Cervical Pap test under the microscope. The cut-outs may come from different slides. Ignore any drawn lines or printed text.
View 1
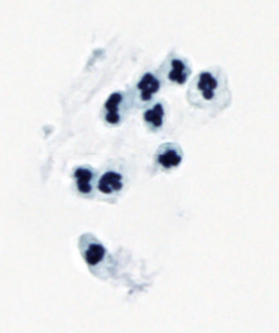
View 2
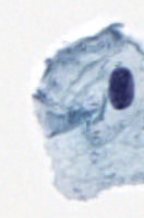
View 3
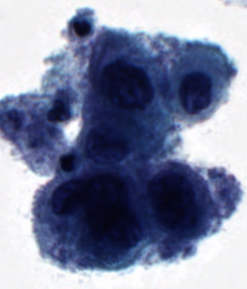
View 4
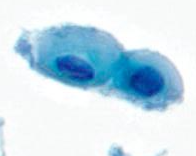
View 1: neutrophil(s)
View 2: intermediate squamous cell(s)
View 3: squamous metaplasia
View 4: parabasal cell(s)